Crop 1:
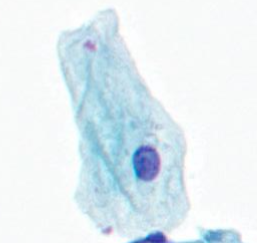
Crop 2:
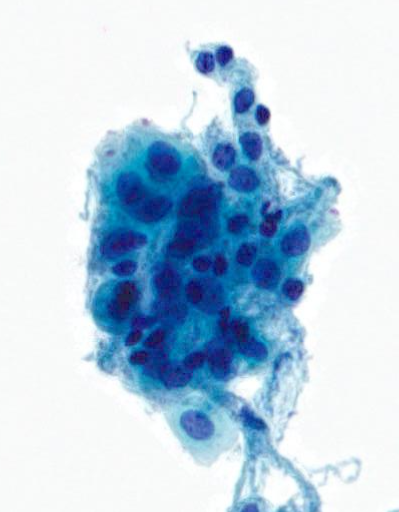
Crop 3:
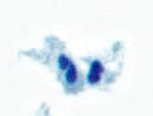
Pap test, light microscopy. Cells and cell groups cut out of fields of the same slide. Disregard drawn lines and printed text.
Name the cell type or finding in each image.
Crop 1: intermediate squamous cell(s)
Crop 2: parabasal cell(s)
Crop 3: polymorphonuclear neutrophil(s)